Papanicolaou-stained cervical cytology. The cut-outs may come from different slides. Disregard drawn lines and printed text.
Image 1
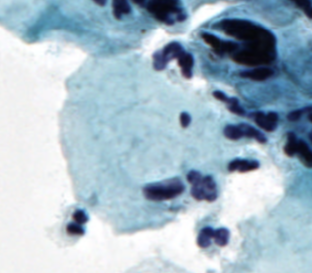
Finding: superficial squamous cell(s)
Category: normal cellular component
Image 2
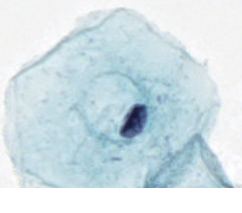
Finding: intermediate squamous cell(s)
Category: normal cellular component
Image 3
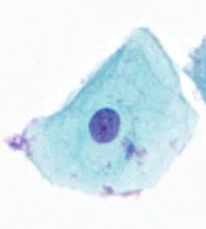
Finding: intermediate squamous cell(s)
Category: normal cellular component